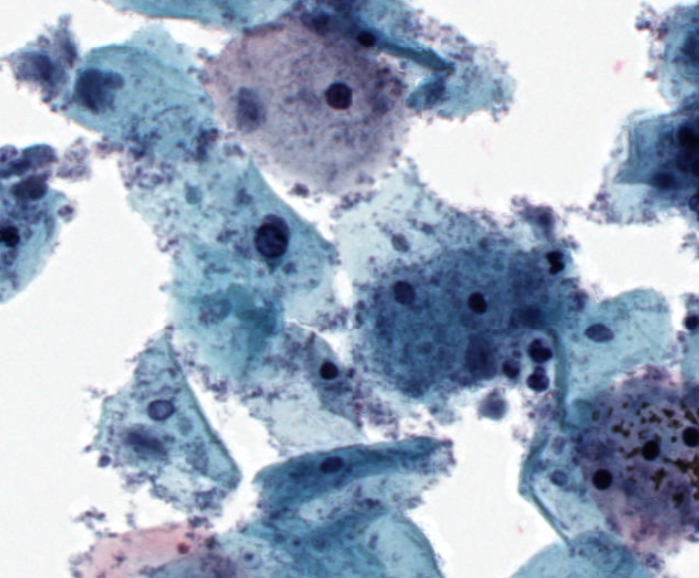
Gynecologic cytology (Pap test).
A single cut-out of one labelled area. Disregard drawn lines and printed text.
This shows shift in flora suggestive of bacterial vaginosis.